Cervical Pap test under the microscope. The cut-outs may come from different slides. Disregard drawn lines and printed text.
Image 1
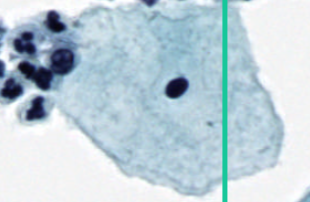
Intermediate squamous cell(s). Category: normal cellular component.
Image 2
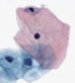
Read as superficial squamous cell(s).
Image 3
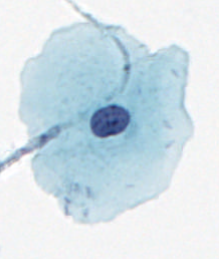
Interpretation: fungal organisms morphologically consistent with Candida spp.
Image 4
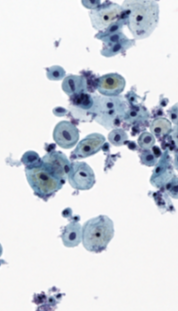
Parabasal cell(s).
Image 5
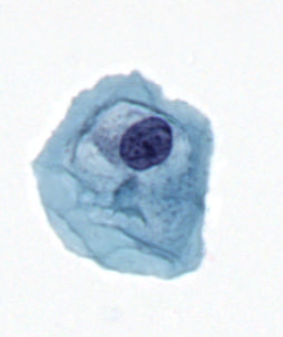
The finding here is low-grade squamous intraepithelial lesion (LSIL).